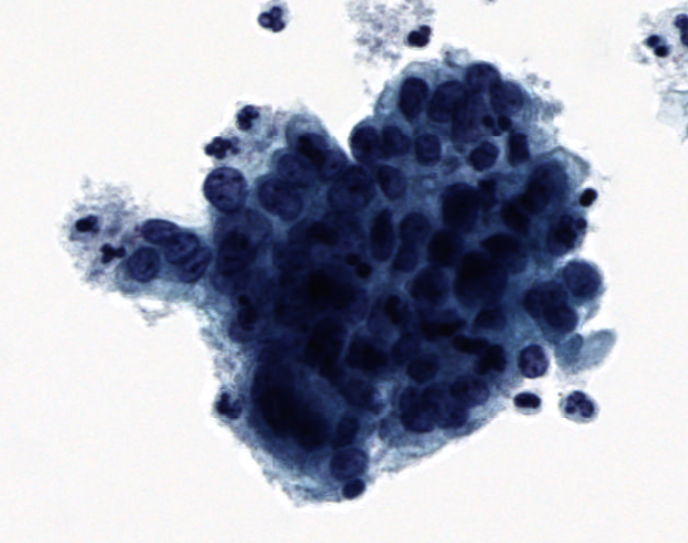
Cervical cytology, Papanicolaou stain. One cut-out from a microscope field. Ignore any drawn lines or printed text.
The finding here is atypical squamous cells, cannot exclude HSIL (ASC-H).